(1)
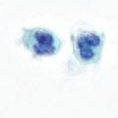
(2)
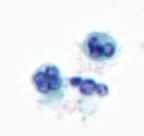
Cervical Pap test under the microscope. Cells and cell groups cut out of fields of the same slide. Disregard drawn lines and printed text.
Image 1: neutrophil(s)
Image 2: neutrophil(s)